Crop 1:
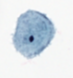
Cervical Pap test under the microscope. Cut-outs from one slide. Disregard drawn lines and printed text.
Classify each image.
This shows superficial squamous cell(s).
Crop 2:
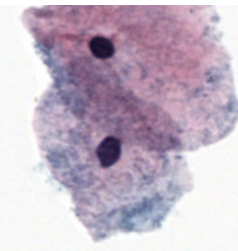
Superficial squamous cell(s). Category: normal cellular component.
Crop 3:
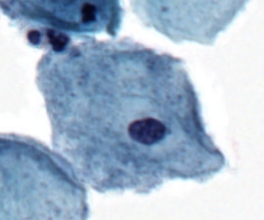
Intermediate squamous cell(s). Category: normal cellular component.
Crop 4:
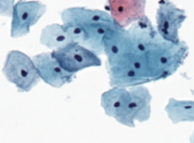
Interpretation: superficial squamous cell(s).
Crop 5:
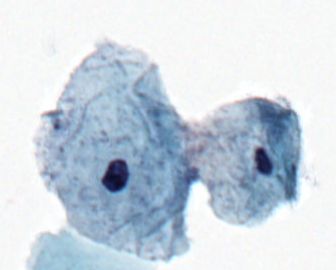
Interpretation: intermediate squamous cell(s).
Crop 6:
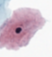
Superficial squamous cell(s).
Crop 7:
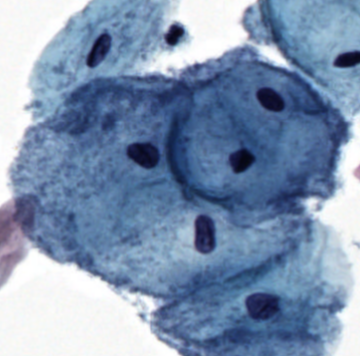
Interpretation: intermediate squamous cell(s).
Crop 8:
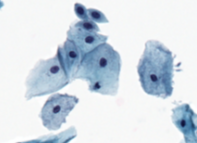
The finding here is intermediate squamous cell(s).